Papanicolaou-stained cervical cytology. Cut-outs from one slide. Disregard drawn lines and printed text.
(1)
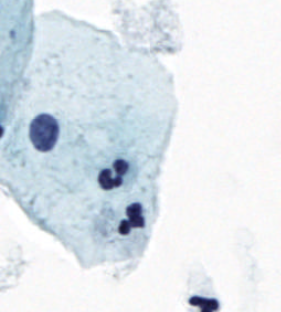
This shows intermediate squamous cell(s).
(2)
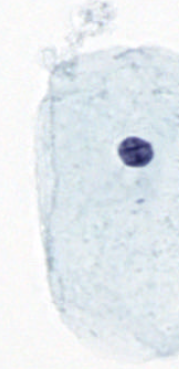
Intermediate squamous cell(s).
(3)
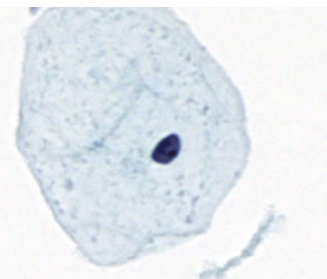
Interpretation: superficial squamous cell(s).
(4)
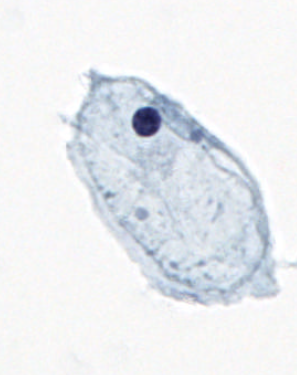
This shows intermediate squamous cell(s).